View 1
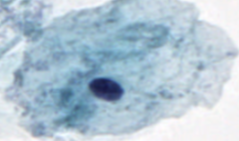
Papanicolaou-stained cervical cytology.
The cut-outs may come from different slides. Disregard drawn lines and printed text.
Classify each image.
Seen here: intermediate squamous cell(s) (category: normal cellular component).
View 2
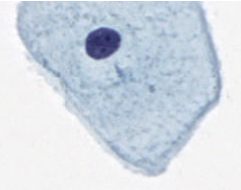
The finding here is intermediate squamous cell(s).
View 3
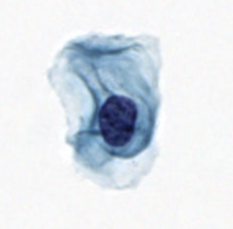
Atypical squamous cells of undetermined significance (ASC-US). Category: epithelial cell abnormality, squamous.
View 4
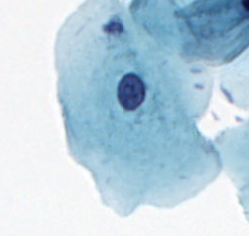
This shows intermediate squamous cell(s).
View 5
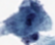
Seen here: shift in flora suggestive of bacterial vaginosis (category: organism).